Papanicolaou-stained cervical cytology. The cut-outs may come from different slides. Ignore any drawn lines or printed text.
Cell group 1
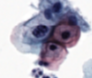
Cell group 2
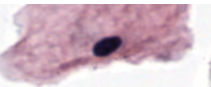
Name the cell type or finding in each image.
Cell group 1: LSIL
Cell group 2: superficial squamous cell(s)